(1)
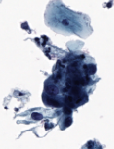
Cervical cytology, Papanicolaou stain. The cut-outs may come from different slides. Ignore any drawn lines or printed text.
{"finding": "LSIL", "category": "epithelial cell abnormality, squamous"}
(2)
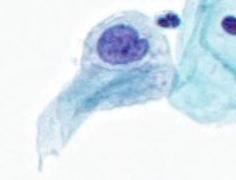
{"finding": "LSIL", "category": "epithelial cell abnormality, squamous"}